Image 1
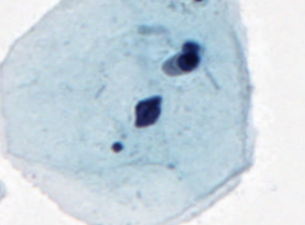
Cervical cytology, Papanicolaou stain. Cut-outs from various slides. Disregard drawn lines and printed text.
Interpretation: superficial squamous cell(s).
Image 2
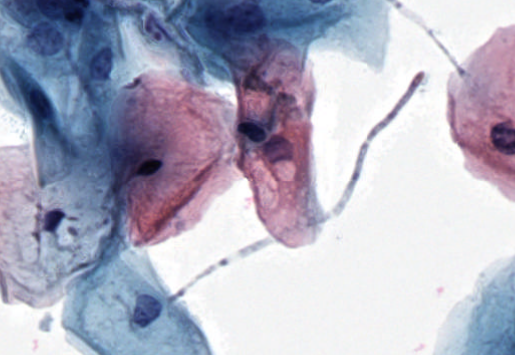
Candida spp.
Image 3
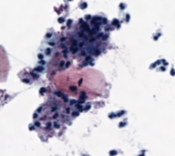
Gardnerella vaginalis.
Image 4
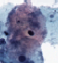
Gardnerella vaginalis.
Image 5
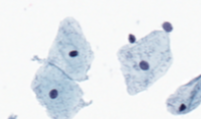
Intermediate squamous cell(s).